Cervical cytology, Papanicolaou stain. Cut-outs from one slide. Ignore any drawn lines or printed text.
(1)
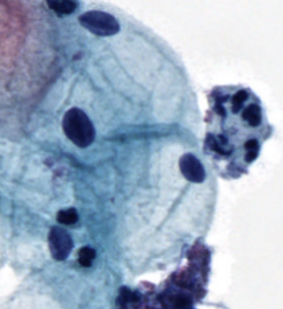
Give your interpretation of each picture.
Interpretation: intermediate squamous cell(s).
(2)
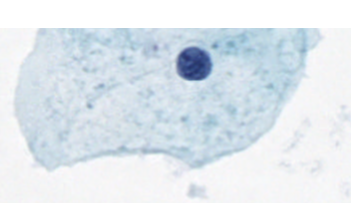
Seen here: intermediate squamous cell(s) (category: normal cellular component).